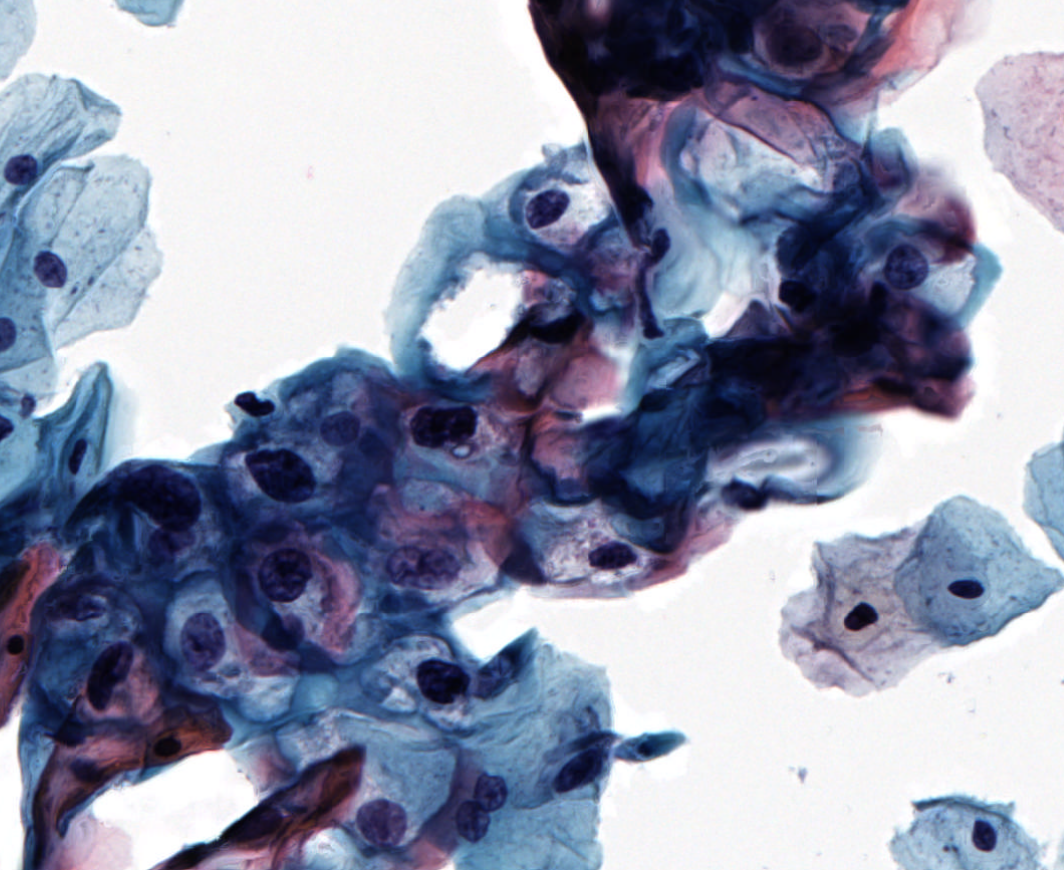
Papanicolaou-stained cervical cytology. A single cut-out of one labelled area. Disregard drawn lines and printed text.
{"finding": "LSIL", "category": "epithelial cell abnormality, squamous"}